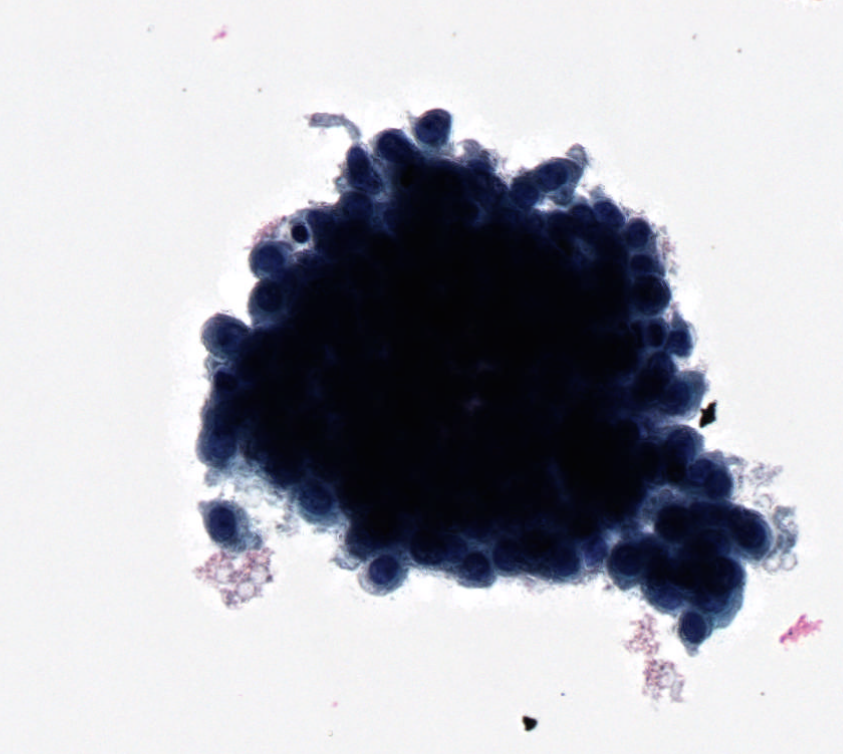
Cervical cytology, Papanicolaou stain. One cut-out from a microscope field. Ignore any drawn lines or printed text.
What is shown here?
This shows parabasal cell(s).